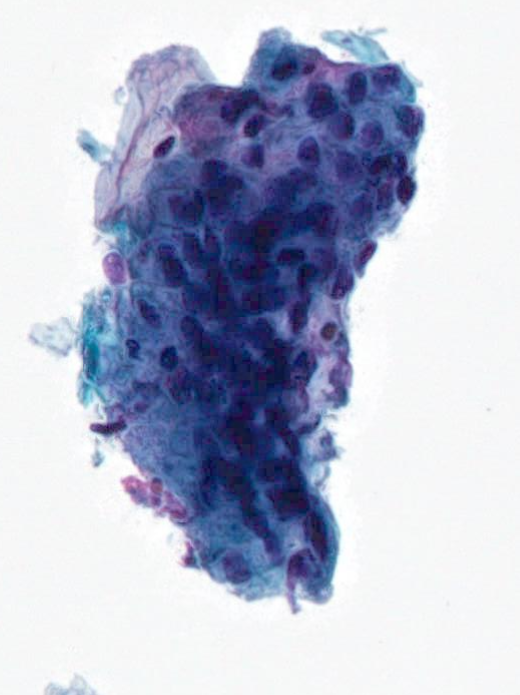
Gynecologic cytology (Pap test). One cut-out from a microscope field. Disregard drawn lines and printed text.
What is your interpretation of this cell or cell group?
Endocervical cell(s). Category: normal cellular component.